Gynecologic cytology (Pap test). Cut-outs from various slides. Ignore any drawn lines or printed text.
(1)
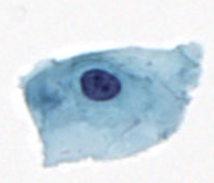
Finding: intermediate squamous cell(s)
Category: normal cellular component
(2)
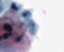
Finding: Trichomonas vaginalis
Category: organism
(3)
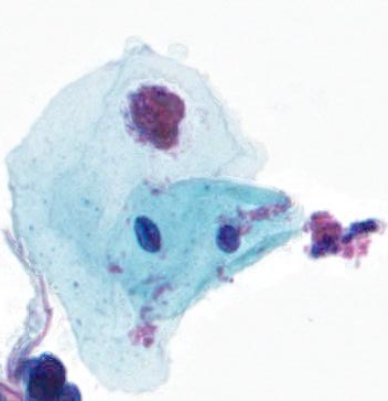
Finding: intermediate squamous cell(s)
Category: normal cellular component
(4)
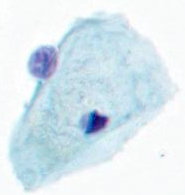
Finding: intermediate squamous cell(s)
Category: normal cellular component